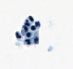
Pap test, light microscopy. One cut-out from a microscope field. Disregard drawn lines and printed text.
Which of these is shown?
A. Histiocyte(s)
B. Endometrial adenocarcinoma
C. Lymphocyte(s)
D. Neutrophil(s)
D. Neutrophil(s)